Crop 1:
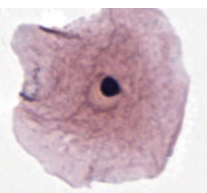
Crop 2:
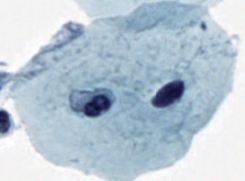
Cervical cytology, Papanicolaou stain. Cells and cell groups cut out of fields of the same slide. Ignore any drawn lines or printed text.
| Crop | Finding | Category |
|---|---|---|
| 1 | superficial squamous cell(s) | normal cellular component |
| 2 | intermediate squamous cell(s) | normal cellular component |